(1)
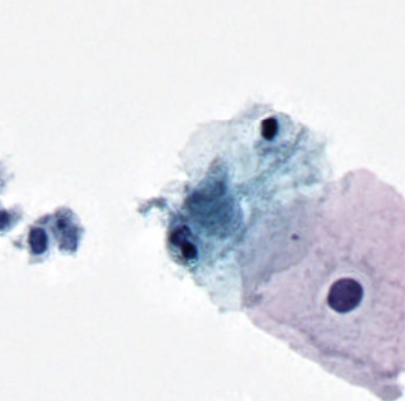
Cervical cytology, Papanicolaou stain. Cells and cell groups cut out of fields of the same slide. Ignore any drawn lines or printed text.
Interpretation: Trichomonas vaginalis.
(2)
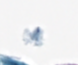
Interpretation: Trichomonas vaginalis.